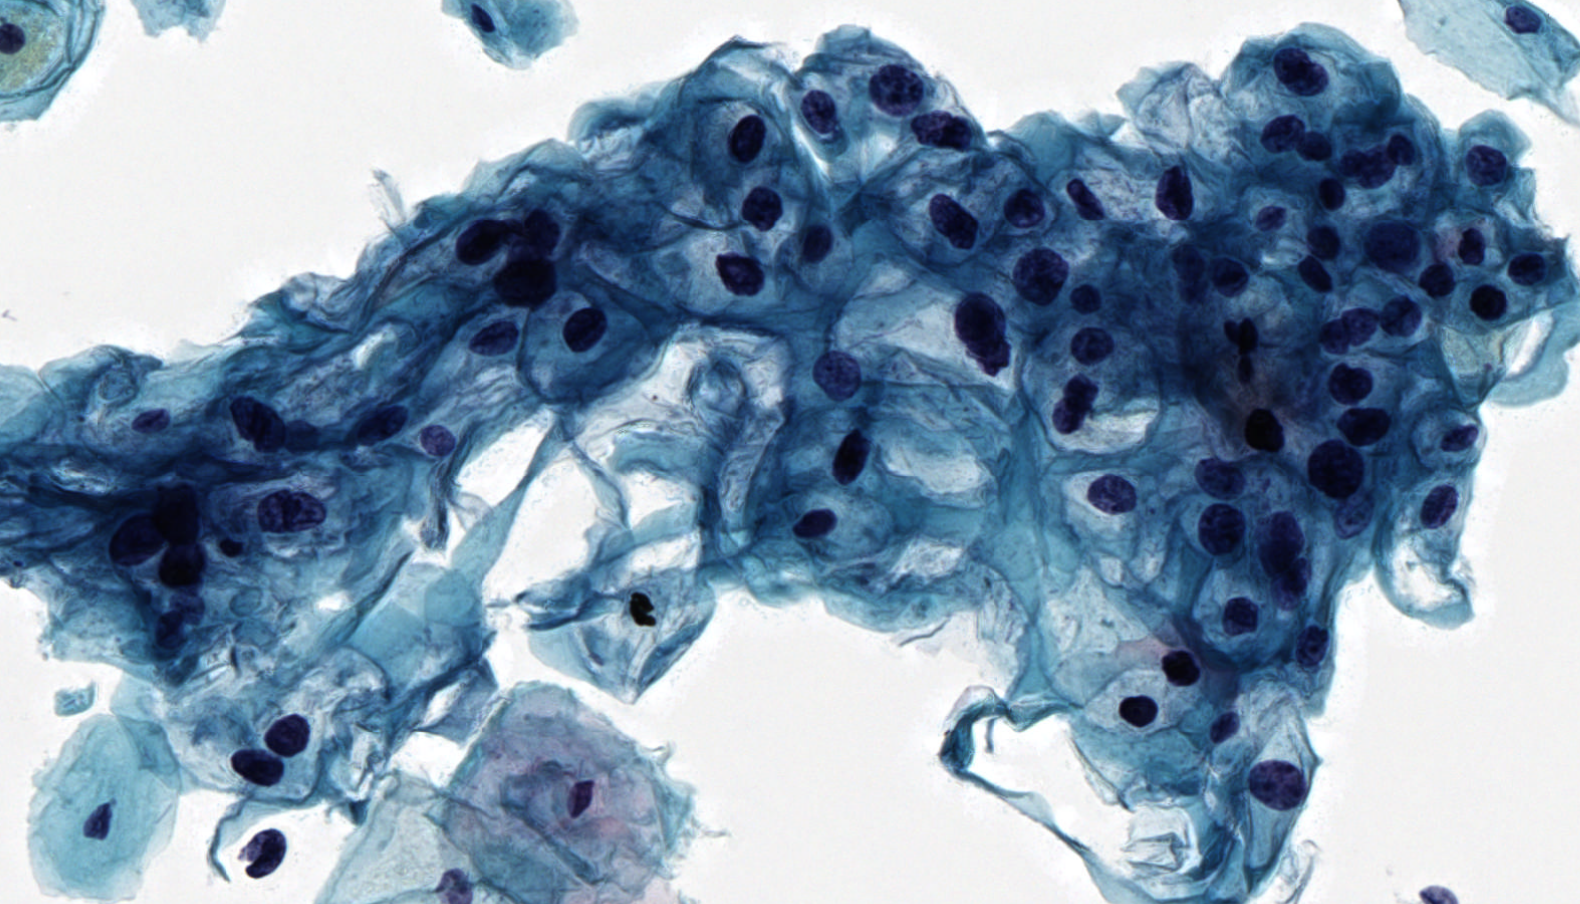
Pap test, light microscopy.
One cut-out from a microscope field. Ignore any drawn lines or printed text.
The finding here is LSIL.